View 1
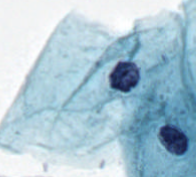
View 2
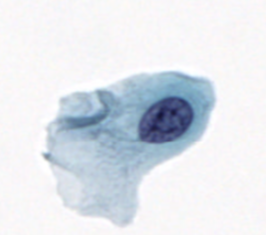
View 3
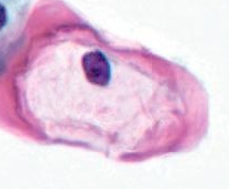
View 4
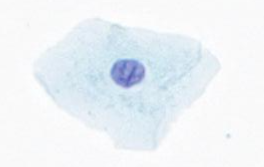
Papanicolaou-stained cervical cytology.
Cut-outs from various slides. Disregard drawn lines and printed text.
View 1: intermediate squamous cell(s)
View 2: LSIL
View 3: ASC-US
View 4: intermediate squamous cell(s)